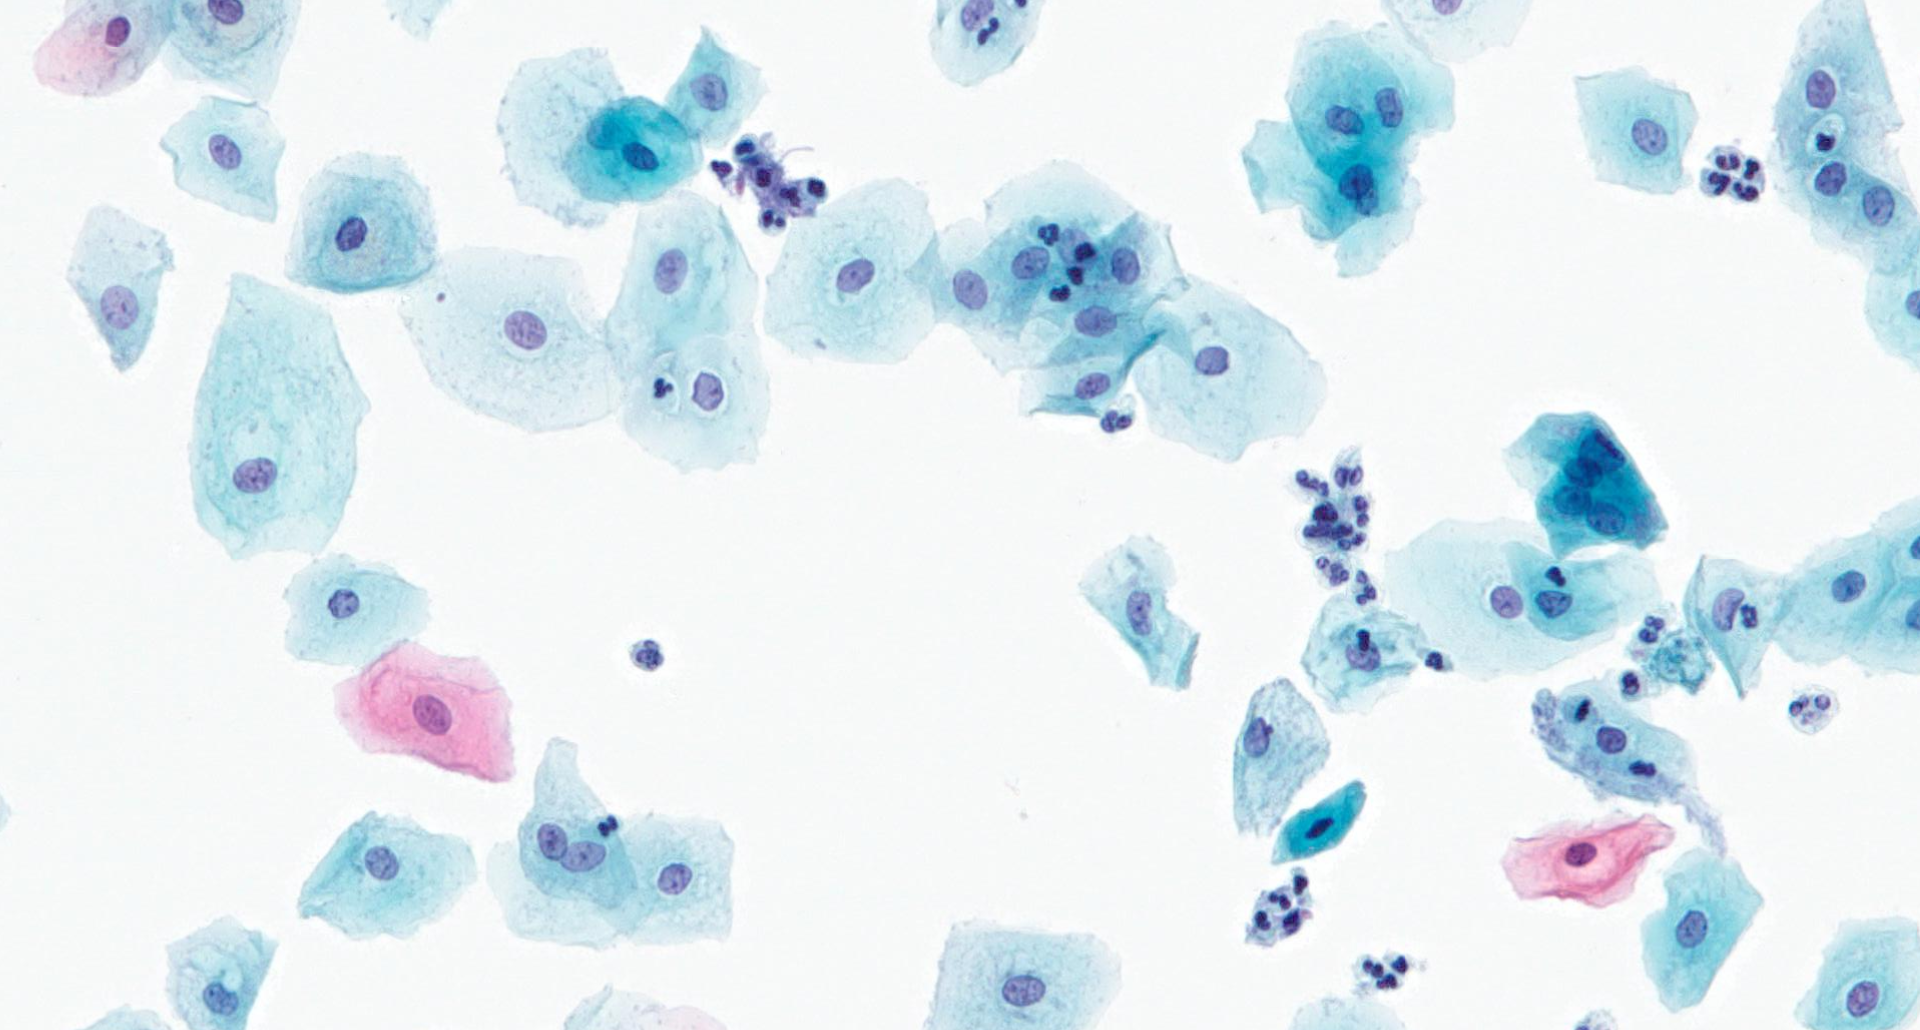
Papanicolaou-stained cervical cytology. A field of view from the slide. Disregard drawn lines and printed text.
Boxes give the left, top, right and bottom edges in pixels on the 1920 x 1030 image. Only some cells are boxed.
1. Intermediate squamous cell(s): left=174, top=301, right=383, bottom=559
2. Keratotic change: left=334, top=626, right=524, bottom=798
3. Intermediate squamous cell(s): left=609, top=196, right=748, bottom=379
4. Intermediate squamous cell(s): left=1138, top=287, right=1326, bottom=478
5. Intermediate squamous cell(s): left=1394, top=502, right=1572, bottom=676
6. Superficial squamous cell(s): left=1481, top=790, right=1670, bottom=931
7. Intermediate squamous cell(s): left=1551, top=58, right=1715, bottom=212